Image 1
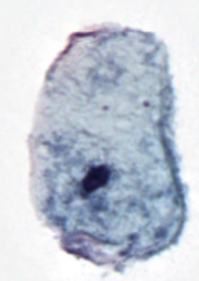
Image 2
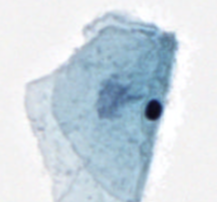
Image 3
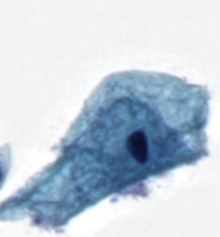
Cervical cytology, Papanicolaou stain.
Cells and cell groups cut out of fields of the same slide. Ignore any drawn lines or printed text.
Image 1: superficial squamous cell(s)
Image 2: superficial squamous cell(s)
Image 3: superficial squamous cell(s)